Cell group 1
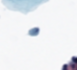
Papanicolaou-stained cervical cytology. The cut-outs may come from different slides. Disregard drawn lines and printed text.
Read as Trichomonas vaginalis.
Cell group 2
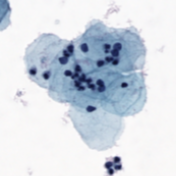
Interpretation: intermediate squamous cell(s).
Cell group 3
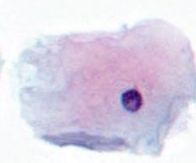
Read as superficial squamous cell(s).
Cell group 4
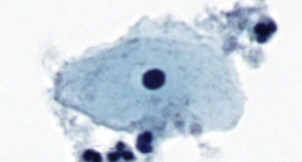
Interpretation: intermediate squamous cell(s).
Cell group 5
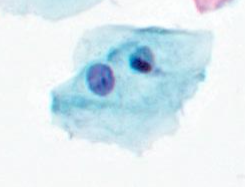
This shows intermediate squamous cell(s).